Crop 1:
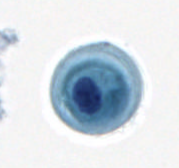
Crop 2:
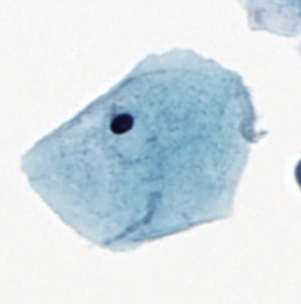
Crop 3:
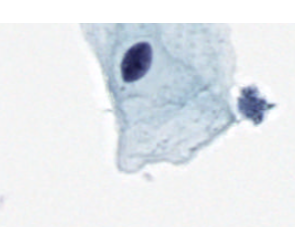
Cervical cytology, Papanicolaou stain.
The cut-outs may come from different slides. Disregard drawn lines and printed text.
Crop 1: parabasal cell(s)
Crop 2: superficial squamous cell(s)
Crop 3: intermediate squamous cell(s)